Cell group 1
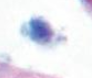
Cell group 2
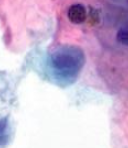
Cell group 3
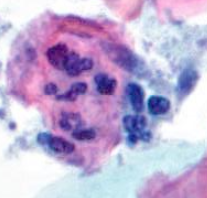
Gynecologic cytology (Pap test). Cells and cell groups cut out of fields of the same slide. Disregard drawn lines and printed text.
Cell group 1: Trichomonas vaginalis
Cell group 2: Trichomonas vaginalis
Cell group 3: polymorphonuclear neutrophil(s)